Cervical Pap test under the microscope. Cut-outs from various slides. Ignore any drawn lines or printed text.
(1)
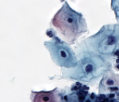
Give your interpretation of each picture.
Interpretation: squamous cell(s) with a perinuclear halo.
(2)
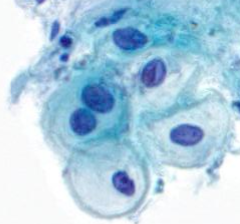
Seen here: high-grade squamous intraepithelial lesion (HSIL) (category: epithelial cell abnormality, squamous).